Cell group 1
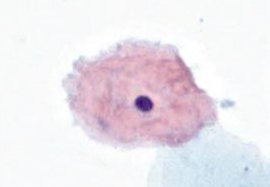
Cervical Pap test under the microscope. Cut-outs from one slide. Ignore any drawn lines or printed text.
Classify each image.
Seen here: superficial squamous cell(s) (category: normal cellular component).
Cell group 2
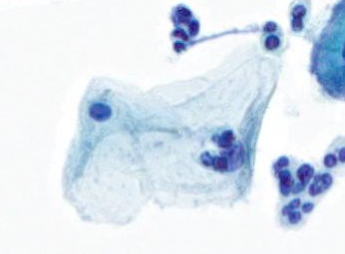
Superficial squamous cell(s). Category: normal cellular component.
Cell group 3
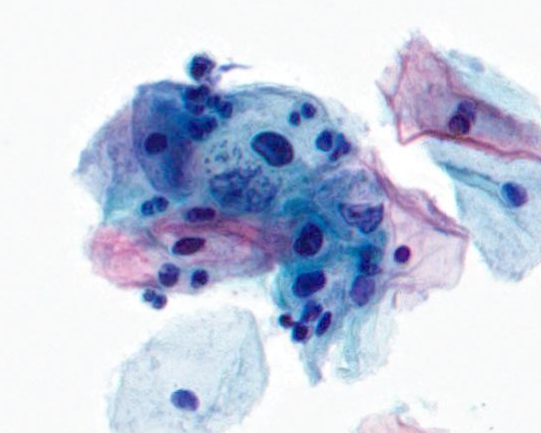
The finding here is atypical squamous cells of undetermined significance (ASC-US).
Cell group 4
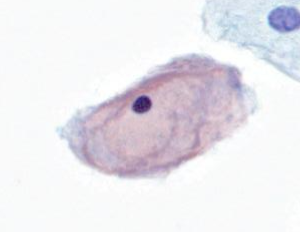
Superficial squamous cell(s).
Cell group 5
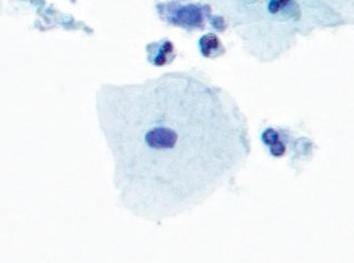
Interpretation: intermediate squamous cell(s).
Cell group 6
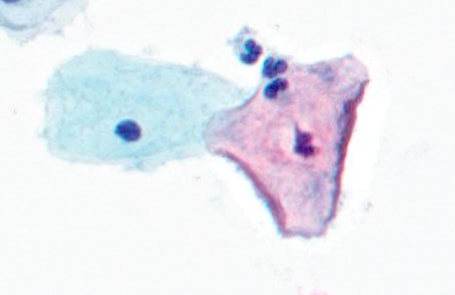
Superficial squamous cell(s).